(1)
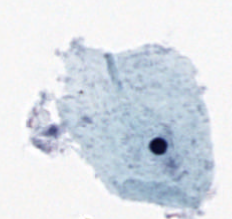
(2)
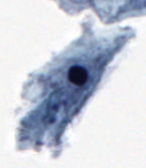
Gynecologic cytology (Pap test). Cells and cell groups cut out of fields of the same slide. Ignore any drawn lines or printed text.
Image 1: superficial squamous cell(s)
Image 2: intermediate squamous cell(s)